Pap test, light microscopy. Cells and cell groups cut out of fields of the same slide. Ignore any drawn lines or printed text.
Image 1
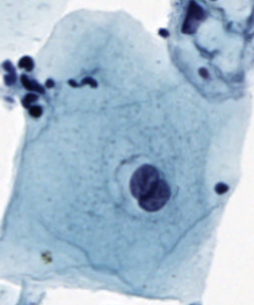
{"finding": "intermediate squamous cell(s)", "category": "normal cellular component"}
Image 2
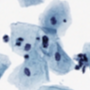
{"finding": "intermediate squamous cell(s)", "category": "normal cellular component"}
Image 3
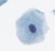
{"finding": "intermediate squamous cell(s)", "category": "normal cellular component"}